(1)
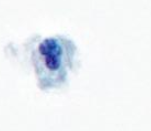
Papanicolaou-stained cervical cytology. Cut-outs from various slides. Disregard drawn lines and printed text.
Polymorphonuclear neutrophil(s).
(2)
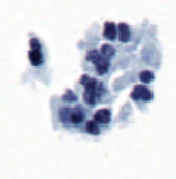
Polymorphonuclear neutrophil(s).
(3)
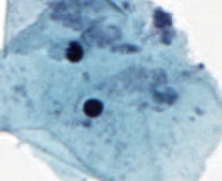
Superficial squamous cell(s).
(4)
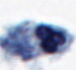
Read as polymorphonuclear neutrophil(s).